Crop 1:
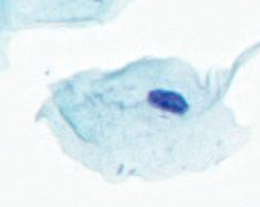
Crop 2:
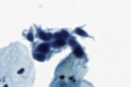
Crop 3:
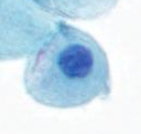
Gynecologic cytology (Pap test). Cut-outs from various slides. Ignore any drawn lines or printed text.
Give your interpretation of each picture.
Crop 1: superficial squamous cell(s)
Crop 2: squamous metaplasia
Crop 3: intermediate squamous cell(s)